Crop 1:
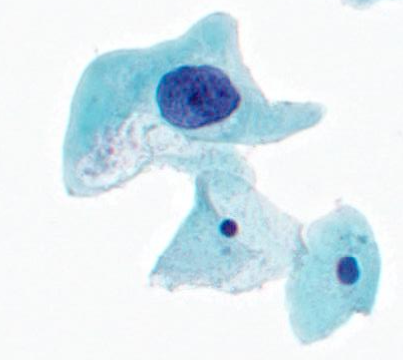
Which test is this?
Papanicolaou-stained cervical cytology.
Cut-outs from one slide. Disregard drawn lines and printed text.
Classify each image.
Read as LSIL.
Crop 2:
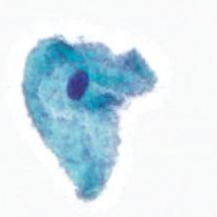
Shift in flora suggestive of bacterial vaginosis. Category: organism.
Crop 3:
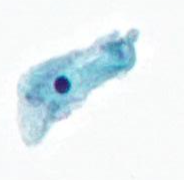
The finding here is superficial squamous cell(s).
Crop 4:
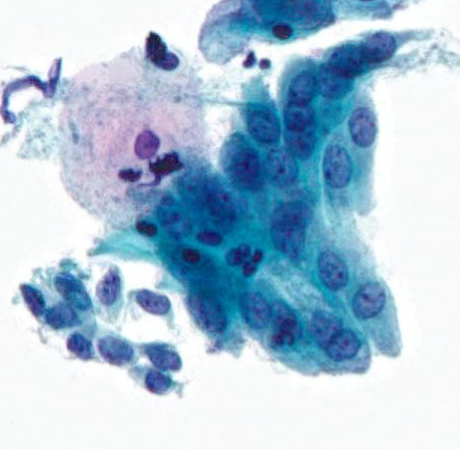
Endocervical cell(s).
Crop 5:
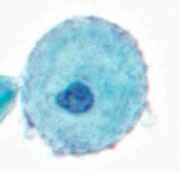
Interpretation: shift in flora suggestive of bacterial vaginosis.
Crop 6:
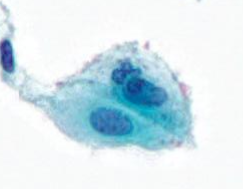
Squamous metaplasia.